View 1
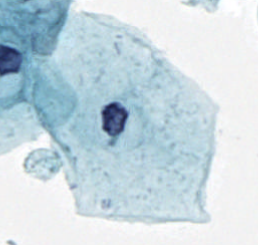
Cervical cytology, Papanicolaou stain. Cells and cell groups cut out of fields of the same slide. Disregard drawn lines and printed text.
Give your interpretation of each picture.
Read as intermediate squamous cell(s).
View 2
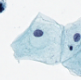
Intermediate squamous cell(s).
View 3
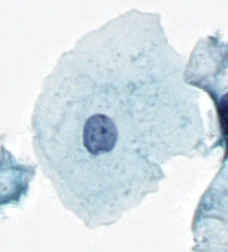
Read as intermediate squamous cell(s).
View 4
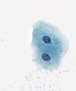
The finding here is intermediate squamous cell(s).